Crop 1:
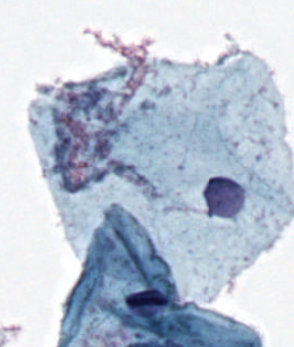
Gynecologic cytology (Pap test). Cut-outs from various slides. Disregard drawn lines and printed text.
Finding: intermediate squamous cell(s)
Category: normal cellular component
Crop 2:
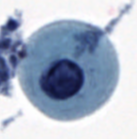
Finding: parabasal cell(s)
Category: normal cellular component
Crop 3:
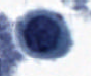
Finding: high-grade squamous intraepithelial lesion (HSIL)
Category: epithelial cell abnormality, squamous
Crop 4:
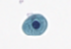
Finding: parabasal cell(s)
Category: normal cellular component
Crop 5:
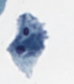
Finding: shift in flora suggestive of bacterial vaginosis
Category: organism
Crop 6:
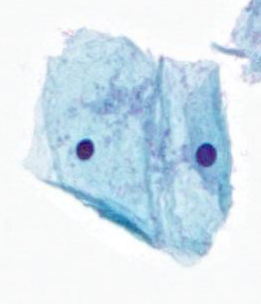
Finding: superficial squamous cell(s)
Category: normal cellular component